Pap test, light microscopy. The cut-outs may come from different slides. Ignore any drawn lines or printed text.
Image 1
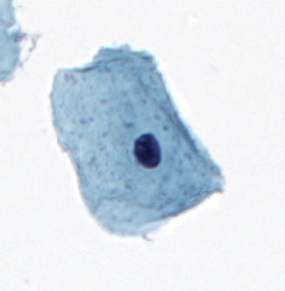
Read as intermediate squamous cell(s).
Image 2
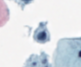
The finding here is basal cell(s).
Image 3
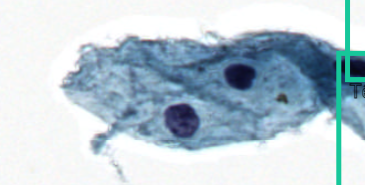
The finding here is intermediate squamous cell(s).
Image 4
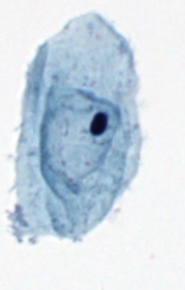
Seen here: superficial squamous cell(s) (category: normal cellular component).
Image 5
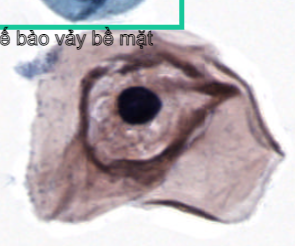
The finding here is low-grade squamous intraepithelial lesion (LSIL).
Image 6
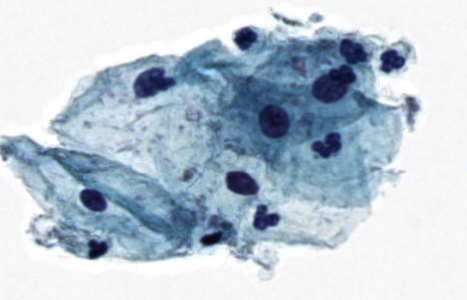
Seen here: intermediate squamous cell(s) (category: normal cellular component).
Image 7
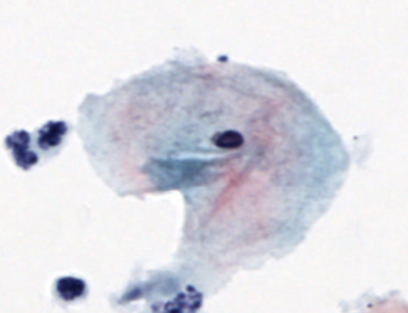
This shows superficial squamous cell(s).
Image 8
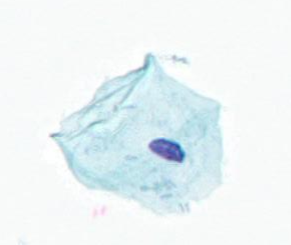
This shows intermediate squamous cell(s).